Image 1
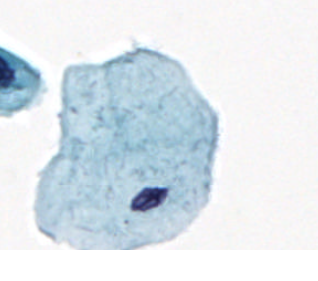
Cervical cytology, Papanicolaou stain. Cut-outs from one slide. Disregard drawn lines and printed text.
Finding: intermediate squamous cell(s)
Category: normal cellular component
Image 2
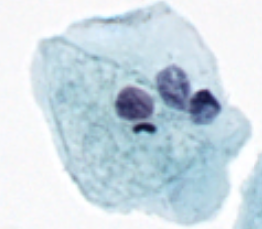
Finding: intermediate squamous cell(s)
Category: normal cellular component
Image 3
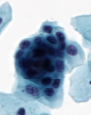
Finding: LSIL
Category: epithelial cell abnormality, squamous
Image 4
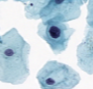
Finding: LSIL
Category: epithelial cell abnormality, squamous